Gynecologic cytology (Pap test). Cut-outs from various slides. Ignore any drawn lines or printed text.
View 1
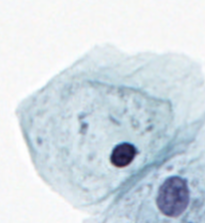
Finding: superficial squamous cell(s)
Category: normal cellular component
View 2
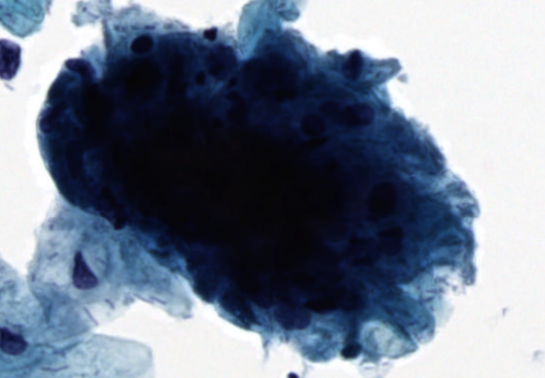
Finding: endocervical glandular cell(s)
Category: normal cellular component
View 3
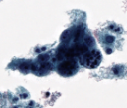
Finding: atypical glandular cells, favor neoplastic
Category: epithelial cell abnormality, glandular
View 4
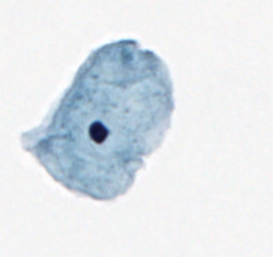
Finding: superficial squamous cell(s)
Category: normal cellular component
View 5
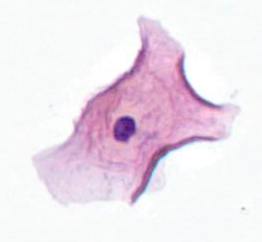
Finding: superficial squamous cell(s)
Category: normal cellular component